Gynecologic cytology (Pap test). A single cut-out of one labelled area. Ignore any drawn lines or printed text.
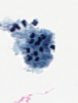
The finding here is neutrophil(s).